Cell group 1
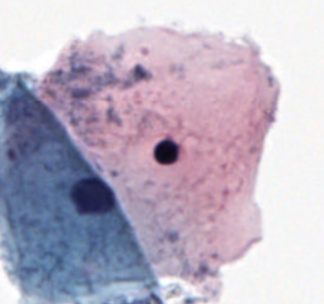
Cervical cytology, Papanicolaou stain.
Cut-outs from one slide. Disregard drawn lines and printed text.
Read as superficial squamous cell(s).
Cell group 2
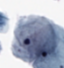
Superficial squamous cell(s).
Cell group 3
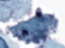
The finding here is shift in flora suggestive of bacterial vaginosis.
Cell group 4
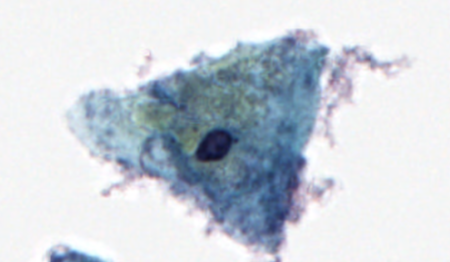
Shift in flora suggestive of bacterial vaginosis.
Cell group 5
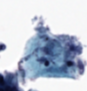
Shift in flora suggestive of bacterial vaginosis. Category: organism.
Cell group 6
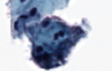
Shift in flora suggestive of bacterial vaginosis.
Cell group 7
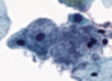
This shows shift in flora suggestive of bacterial vaginosis.
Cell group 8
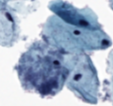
Shift in flora suggestive of bacterial vaginosis. Category: organism.